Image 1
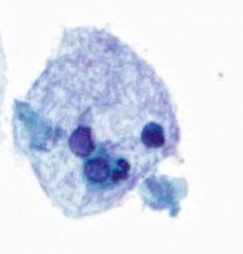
Cervical cytology, Papanicolaou stain.
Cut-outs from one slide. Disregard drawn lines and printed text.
The finding here is shift in flora suggestive of bacterial vaginosis.
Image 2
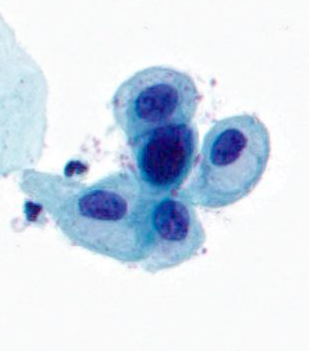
High-grade squamous intraepithelial lesion (HSIL). Category: epithelial cell abnormality, squamous.
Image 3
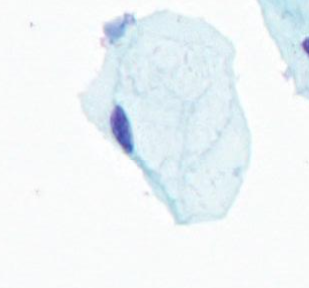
Seen here: superficial squamous cell(s) (category: normal cellular component).
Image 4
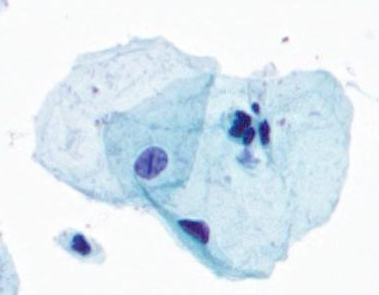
This shows intermediate squamous cell(s).
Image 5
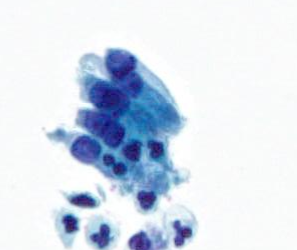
This shows endocervical cell(s).
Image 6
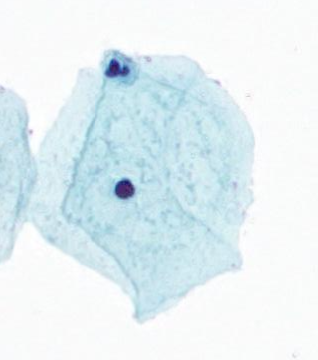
This shows superficial squamous cell(s).
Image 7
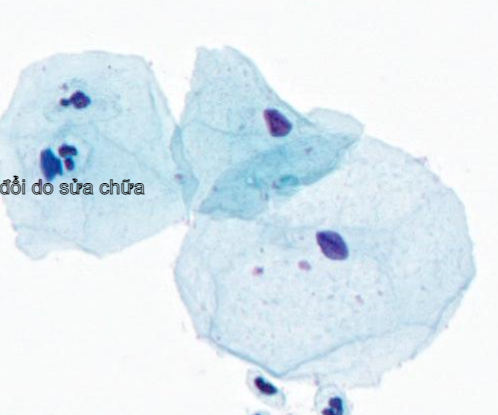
Seen here: intermediate squamous cell(s) (category: normal cellular component).
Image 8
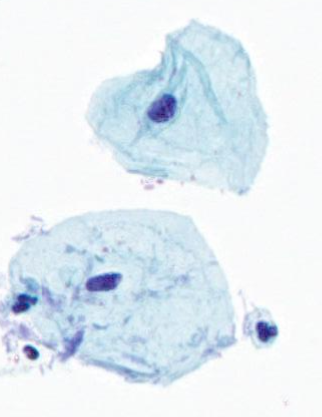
Interpretation: superficial squamous cell(s).